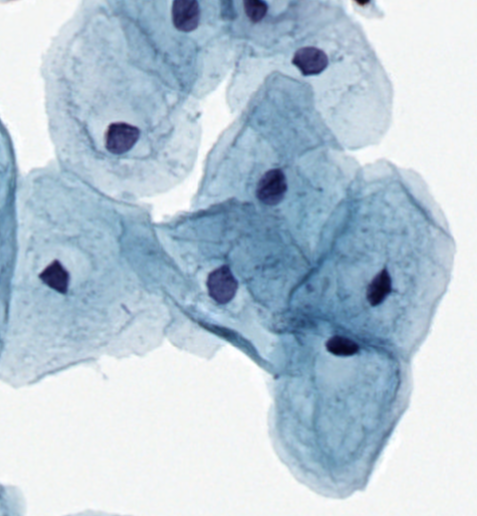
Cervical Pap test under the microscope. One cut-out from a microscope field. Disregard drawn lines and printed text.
Intermediate squamous cell(s). Category: normal cellular component.